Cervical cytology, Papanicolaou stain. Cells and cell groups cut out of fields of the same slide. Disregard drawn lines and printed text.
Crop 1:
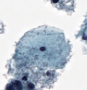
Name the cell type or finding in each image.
Seen here: shift in flora suggestive of bacterial vaginosis (category: organism).
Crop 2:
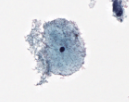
Shift in flora suggestive of bacterial vaginosis.
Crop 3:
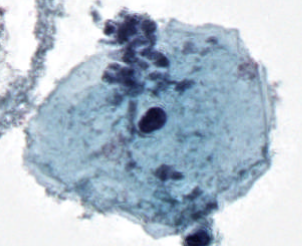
Seen here: superficial squamous cell(s) (category: normal cellular component).
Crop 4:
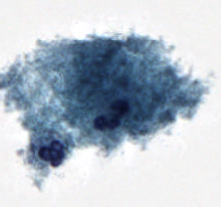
Shift in flora suggestive of bacterial vaginosis. Category: organism.